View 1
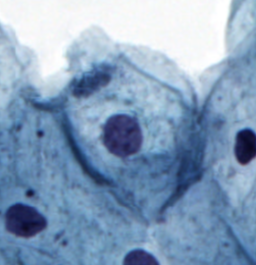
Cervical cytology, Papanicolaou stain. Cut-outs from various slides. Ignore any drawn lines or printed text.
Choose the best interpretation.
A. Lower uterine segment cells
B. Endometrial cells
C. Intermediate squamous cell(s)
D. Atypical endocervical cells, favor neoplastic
C. Intermediate squamous cell(s)
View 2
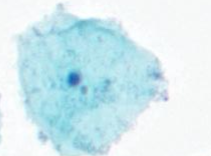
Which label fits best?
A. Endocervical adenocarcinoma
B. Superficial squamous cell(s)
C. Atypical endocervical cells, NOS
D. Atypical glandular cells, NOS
B. Superficial squamous cell(s)
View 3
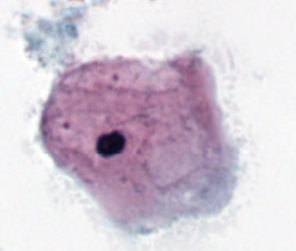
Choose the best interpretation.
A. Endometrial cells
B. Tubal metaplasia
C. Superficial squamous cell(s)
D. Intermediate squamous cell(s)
C. Superficial squamous cell(s)